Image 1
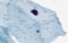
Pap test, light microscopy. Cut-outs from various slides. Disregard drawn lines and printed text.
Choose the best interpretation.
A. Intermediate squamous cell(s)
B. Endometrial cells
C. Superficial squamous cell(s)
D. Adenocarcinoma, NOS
C. Superficial squamous cell(s)
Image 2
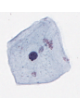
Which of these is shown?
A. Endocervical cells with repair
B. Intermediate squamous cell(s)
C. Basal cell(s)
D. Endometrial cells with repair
B. Intermediate squamous cell(s)
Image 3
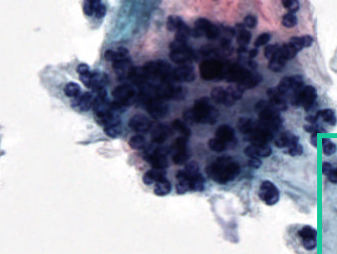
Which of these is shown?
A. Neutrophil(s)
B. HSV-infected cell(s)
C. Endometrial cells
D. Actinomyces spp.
A. Neutrophil(s)